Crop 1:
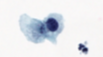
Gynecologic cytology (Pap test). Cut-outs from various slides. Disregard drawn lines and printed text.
Interpretation: ASC-H.
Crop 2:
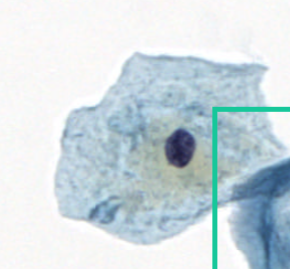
Intermediate squamous cell(s).
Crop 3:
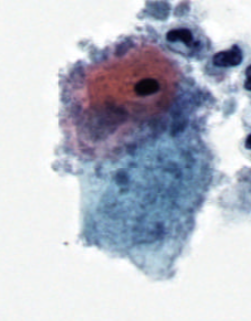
The finding here is Gardnerella vaginalis (shift in flora suggestive of bacterial vaginosis).
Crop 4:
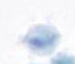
Seen here: Trichomonas vaginalis (category: organism).
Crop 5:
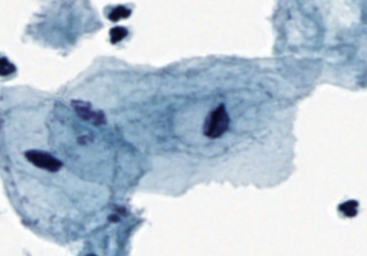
Read as intermediate squamous cell(s).